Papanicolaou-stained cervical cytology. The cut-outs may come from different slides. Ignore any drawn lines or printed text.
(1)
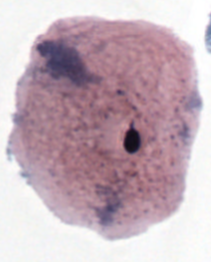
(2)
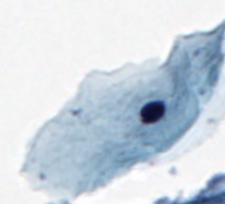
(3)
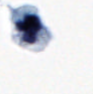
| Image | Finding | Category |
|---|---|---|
| 1 | superficial squamous cell(s) | normal cellular component |
| 2 | superficial squamous cell(s) | normal cellular component |
| 3 | polymorphonuclear neutrophil(s) | - |